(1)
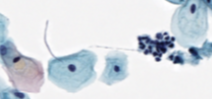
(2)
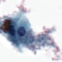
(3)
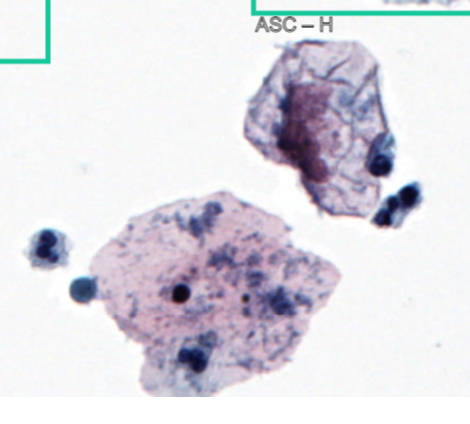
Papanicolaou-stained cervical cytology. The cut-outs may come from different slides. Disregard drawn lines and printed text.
Image 1: Candida spp.
Image 2: squamous metaplasia
Image 3: Gardnerella vaginalis